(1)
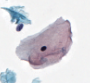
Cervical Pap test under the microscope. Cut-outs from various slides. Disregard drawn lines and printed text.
Seen here: superficial squamous cell(s) (category: normal cellular component).
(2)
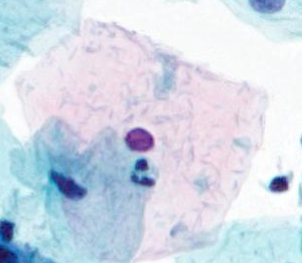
The finding here is superficial squamous cell(s).
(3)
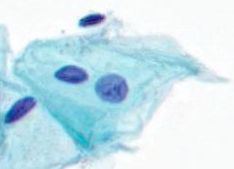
Read as intermediate squamous cell(s).
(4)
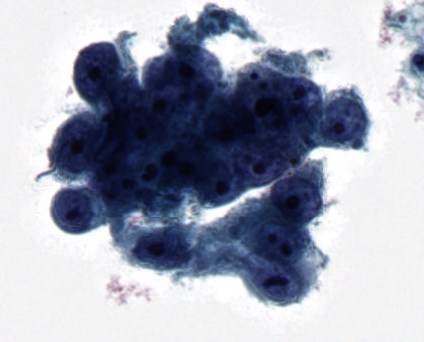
Adenocarcinoma, not otherwise specified.
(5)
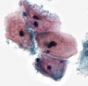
Seen here: superficial squamous cell(s) (category: normal cellular component).